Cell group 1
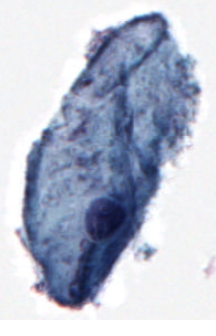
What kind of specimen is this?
Gynecologic cytology (Pap test).
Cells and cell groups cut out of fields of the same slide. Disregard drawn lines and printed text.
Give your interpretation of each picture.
Gardnerella vaginalis (shift in flora suggestive of bacterial vaginosis).
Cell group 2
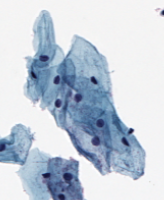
Seen here: intermediate squamous cell(s) (category: normal cellular component).
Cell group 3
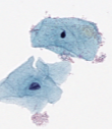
Interpretation: intermediate squamous cell(s).
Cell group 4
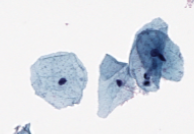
Interpretation: intermediate squamous cell(s).